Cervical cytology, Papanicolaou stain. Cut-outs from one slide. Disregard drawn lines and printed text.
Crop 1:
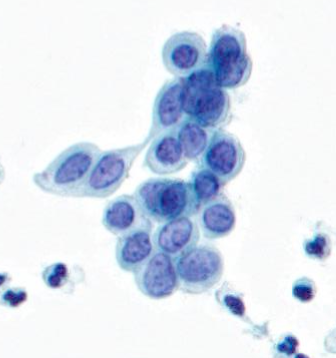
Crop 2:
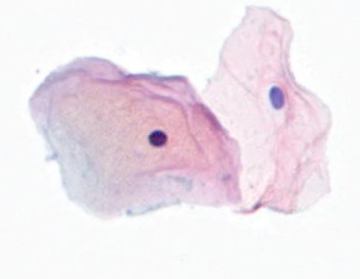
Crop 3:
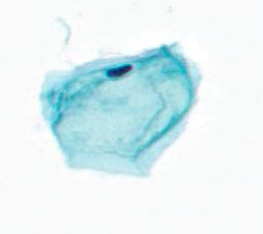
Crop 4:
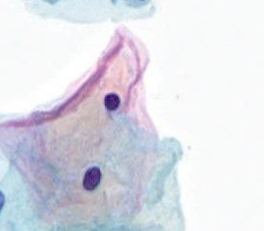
Crop 1: high-grade squamous intraepithelial lesion (HSIL)
Crop 2: superficial squamous cell(s)
Crop 3: superficial squamous cell(s)
Crop 4: superficial squamous cell(s)